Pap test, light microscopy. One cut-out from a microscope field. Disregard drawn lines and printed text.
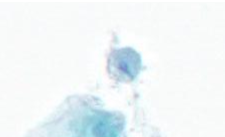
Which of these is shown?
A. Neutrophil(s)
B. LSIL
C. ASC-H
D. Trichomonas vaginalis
D. Trichomonas vaginalis